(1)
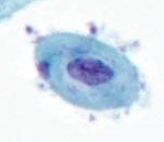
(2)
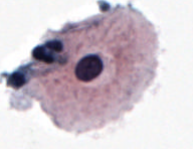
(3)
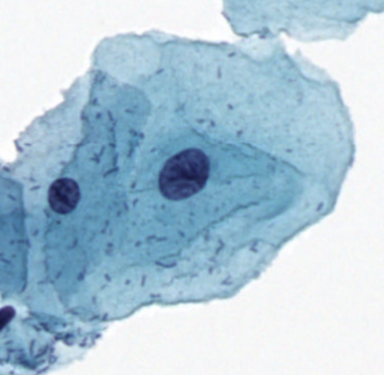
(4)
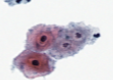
Cervical cytology, Papanicolaou stain.
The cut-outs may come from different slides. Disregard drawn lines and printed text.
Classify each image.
Image 1: squamous metaplasia
Image 2: superficial squamous cell(s)
Image 3: intermediate squamous cell(s)
Image 4: Gardnerella vaginalis (shift in flora suggestive of bacterial vaginosis)